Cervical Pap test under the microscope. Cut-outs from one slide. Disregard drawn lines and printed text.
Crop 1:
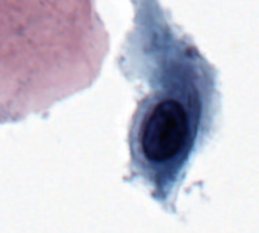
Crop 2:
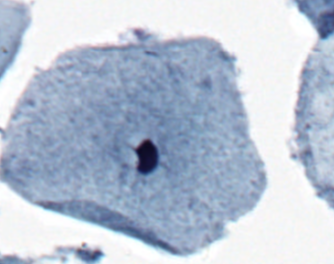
{"crop_1": "ASC-US", "crop_2": "superficial squamous cell(s)"}